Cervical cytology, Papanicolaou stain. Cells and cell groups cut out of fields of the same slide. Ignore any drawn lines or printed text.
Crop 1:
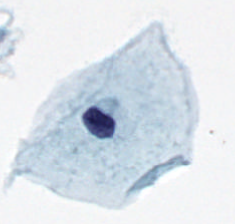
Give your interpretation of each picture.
Interpretation: intermediate squamous cell(s).
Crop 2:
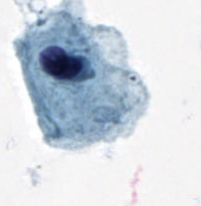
Read as intermediate squamous cell(s).
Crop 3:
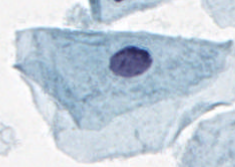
Read as intermediate squamous cell(s).
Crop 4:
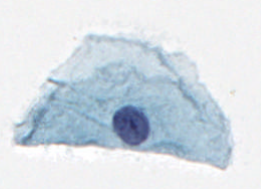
Seen here: intermediate squamous cell(s) (category: normal cellular component).
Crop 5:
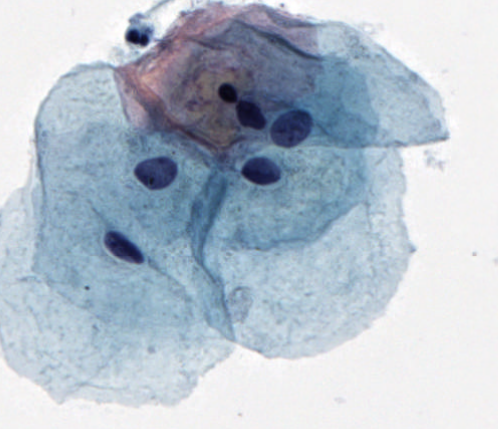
The finding here is intermediate squamous cell(s).